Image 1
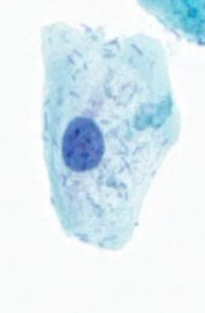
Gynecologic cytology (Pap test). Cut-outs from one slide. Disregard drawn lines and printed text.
{"finding": "ASC-US", "category": "epithelial cell abnormality, squamous"}
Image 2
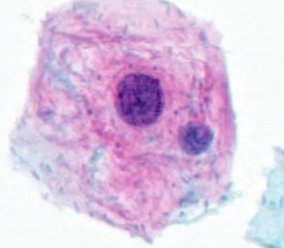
{"finding": "ASC-US", "category": "epithelial cell abnormality, squamous"}
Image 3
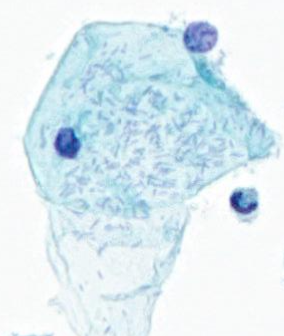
{"finding": "superficial squamous cell(s)", "category": "normal cellular component"}
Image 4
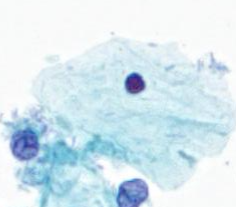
{"finding": "superficial squamous cell(s)", "category": "normal cellular component"}